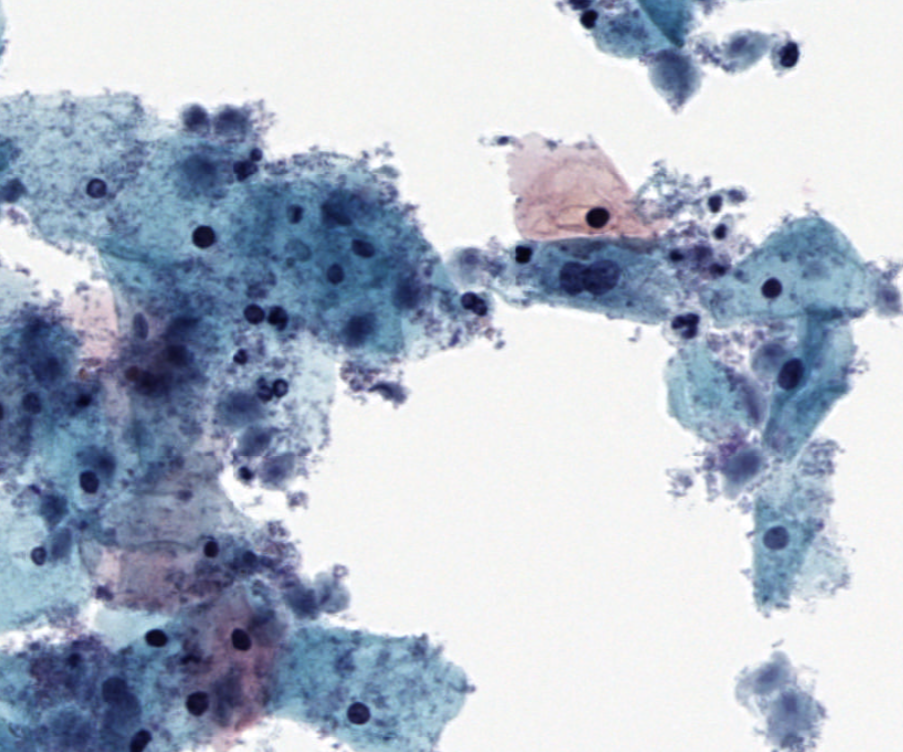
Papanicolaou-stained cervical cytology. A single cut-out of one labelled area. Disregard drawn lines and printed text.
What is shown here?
Seen here: Gardnerella vaginalis (shift in flora suggestive of bacterial vaginosis) (category: organism).